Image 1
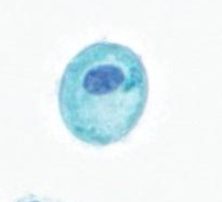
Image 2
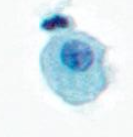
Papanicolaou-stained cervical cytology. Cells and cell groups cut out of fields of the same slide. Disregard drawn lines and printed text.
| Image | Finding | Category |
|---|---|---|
| 1 | squamous metaplasia | non-neoplastic finding |
| 2 | squamous metaplasia | non-neoplastic finding |